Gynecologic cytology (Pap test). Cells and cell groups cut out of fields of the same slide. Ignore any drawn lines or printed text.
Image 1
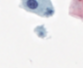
Trichomonas vaginalis. Category: organism.
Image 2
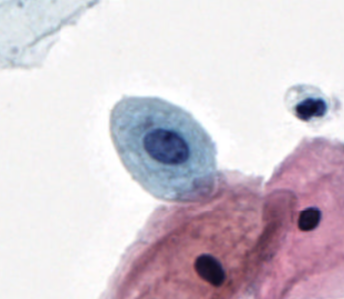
Parabasal cell(s).
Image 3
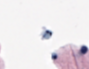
Interpretation: Trichomonas vaginalis.
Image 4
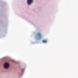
Trichomonas vaginalis.
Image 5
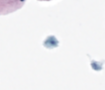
Read as Trichomonas vaginalis.
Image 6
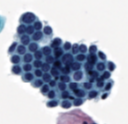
Interpretation: endocervical glandular cell(s).